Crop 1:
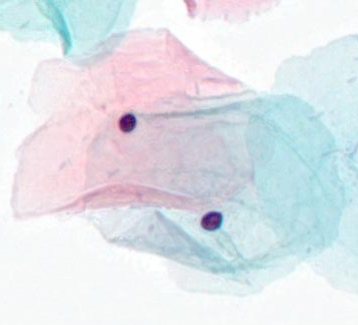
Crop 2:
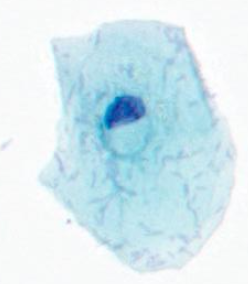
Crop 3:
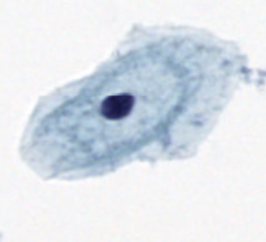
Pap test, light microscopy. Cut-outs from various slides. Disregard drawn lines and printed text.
Crop 1: superficial squamous cell(s)
Crop 2: intermediate squamous cell(s)
Crop 3: intermediate squamous cell(s)